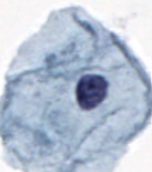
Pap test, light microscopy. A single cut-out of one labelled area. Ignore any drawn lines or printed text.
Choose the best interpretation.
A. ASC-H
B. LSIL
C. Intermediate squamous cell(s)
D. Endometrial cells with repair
C. Intermediate squamous cell(s)